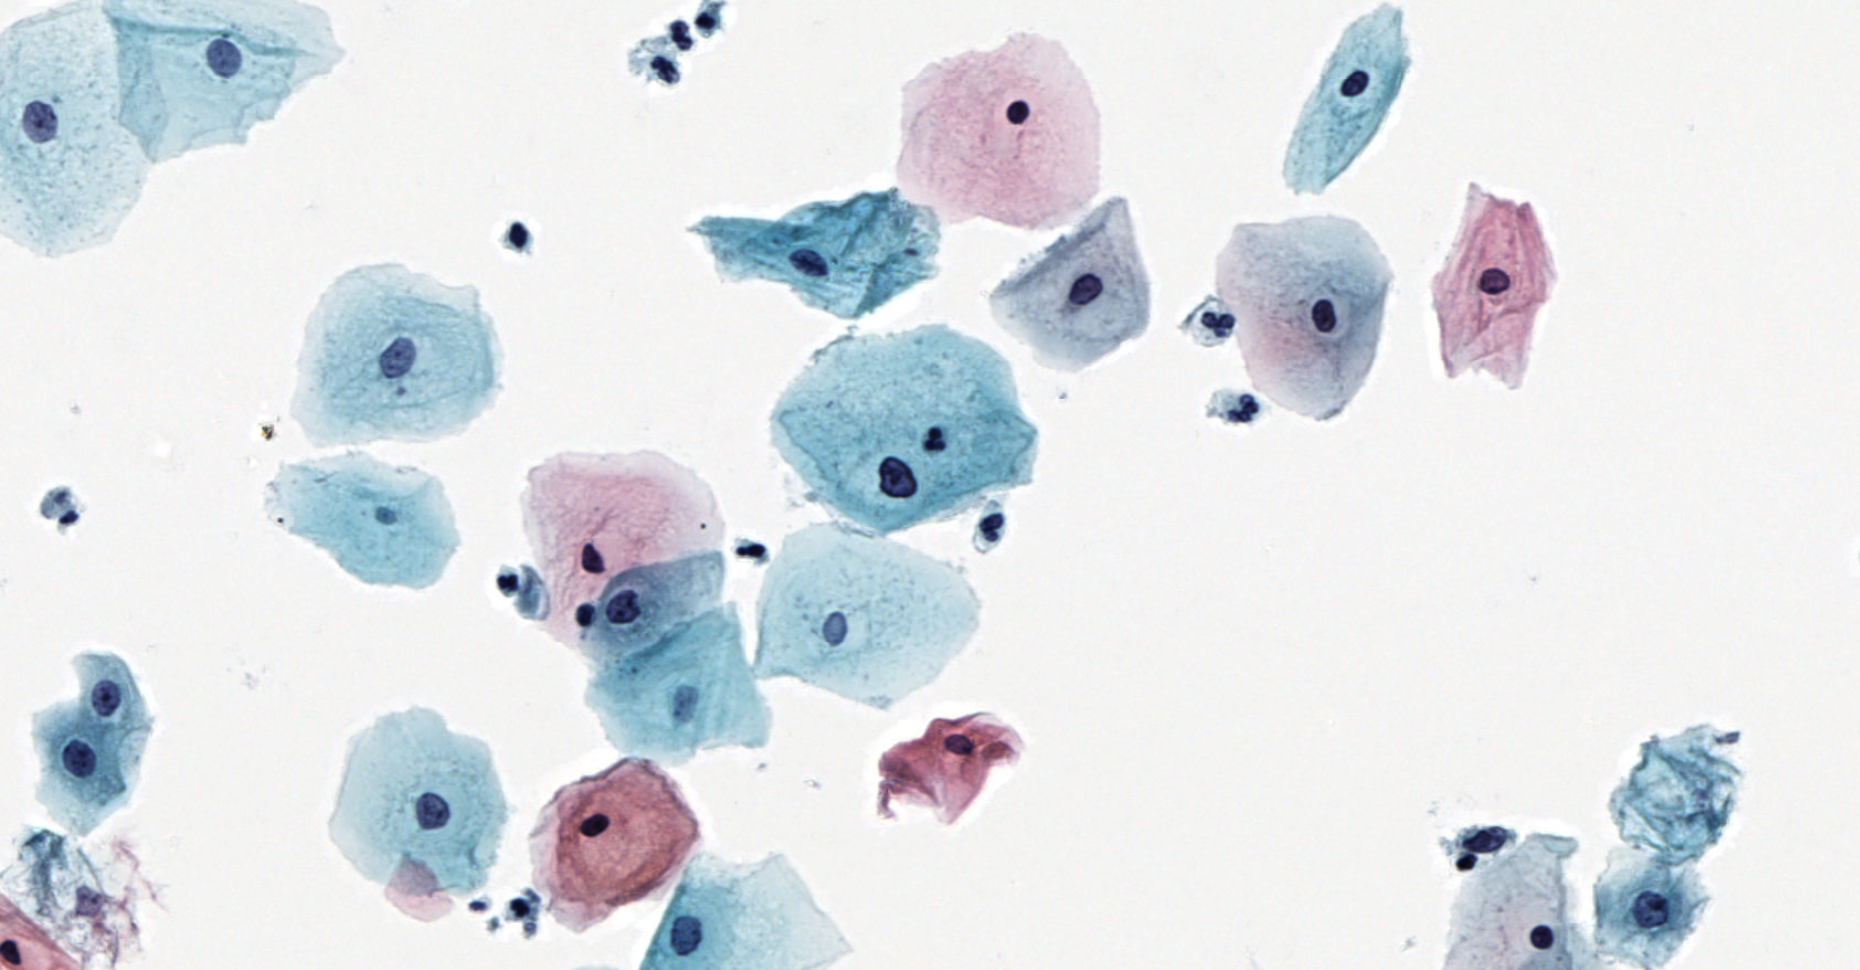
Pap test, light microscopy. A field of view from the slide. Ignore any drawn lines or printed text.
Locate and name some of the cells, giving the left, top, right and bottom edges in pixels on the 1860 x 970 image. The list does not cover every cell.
1. Squamous cell(s) with repair: left=0, top=633, right=242, bottom=871
2. Intermediate squamous cell(s): left=115, top=2, right=344, bottom=206
3. Intermediate squamous cell(s): left=276, top=697, right=543, bottom=936
4. Intermediate squamous cell(s): left=278, top=237, right=534, bottom=482
5. Squamous cell(s) with repair: left=500, top=495, right=728, bottom=692
6. Superficial squamous cell(s): left=543, top=755, right=740, bottom=927
7. Polymorphonuclear neutrophil(s): left=613, top=20, right=756, bottom=135
8. Intermediate squamous cell(s): left=744, top=291, right=1056, bottom=585
9. Intermediate squamous cell(s): left=828, top=685, right=1057, bottom=873
10. Superficial squamous cell(s): left=869, top=29, right=1136, bottom=242
11. Superficial squamous cell(s): left=1199, top=206, right=1416, bottom=473
12. Squamous cell(s) with repair: left=1251, top=13, right=1448, bottom=178
13. Intermediate squamous cell(s): left=1416, top=183, right=1663, bottom=407
14. Squamous cell(s) with repair: left=1554, top=792, right=1756, bottom=970